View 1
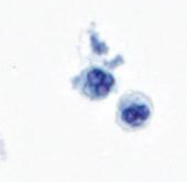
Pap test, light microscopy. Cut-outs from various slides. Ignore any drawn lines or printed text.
Neutrophil(s).
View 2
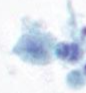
Trichomonas vaginalis. Category: organism.
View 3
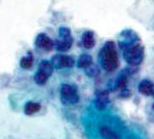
Read as neutrophil(s).
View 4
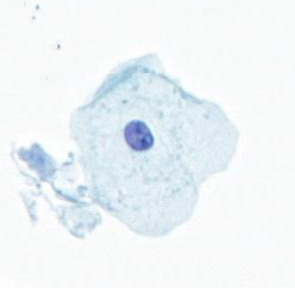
Seen here: intermediate squamous cell(s) (category: normal cellular component).
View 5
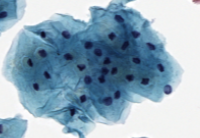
Intermediate squamous cell(s). Category: normal cellular component.
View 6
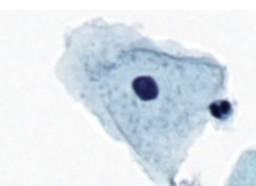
The finding here is intermediate squamous cell(s).